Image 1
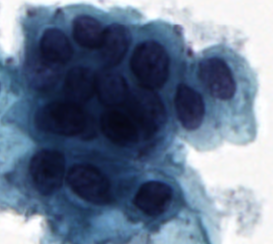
Gynecologic cytology (Pap test).
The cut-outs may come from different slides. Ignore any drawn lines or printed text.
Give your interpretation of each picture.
ASC-H. Category: epithelial cell abnormality, squamous.
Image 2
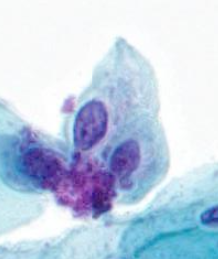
The finding here is low-grade squamous intraepithelial lesion (LSIL).
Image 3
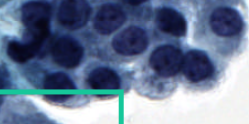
Seen here: parabasal cell(s) (category: normal cellular component).
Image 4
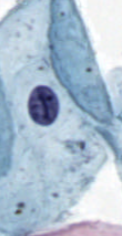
Seen here: intermediate squamous cell(s) (category: normal cellular component).
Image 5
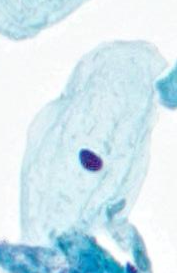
Superficial squamous cell(s).